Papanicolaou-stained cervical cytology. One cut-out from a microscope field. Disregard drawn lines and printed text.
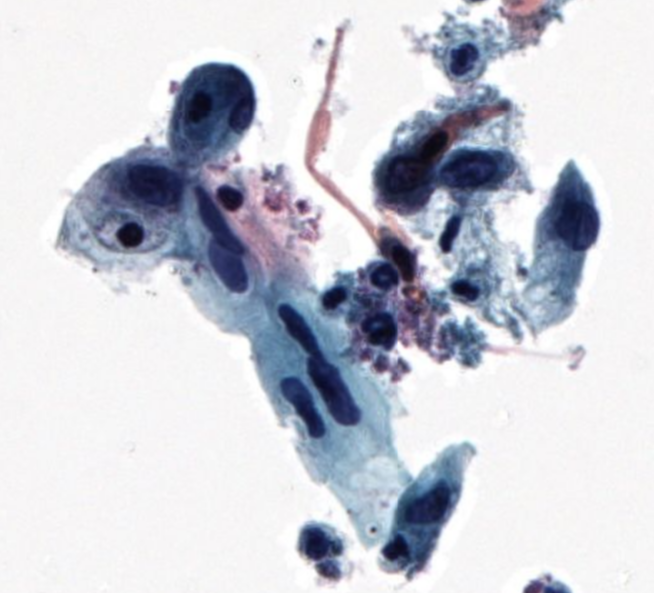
Finding: squamous cell carcinoma (SCC)
Category: epithelial cell abnormality, squamous